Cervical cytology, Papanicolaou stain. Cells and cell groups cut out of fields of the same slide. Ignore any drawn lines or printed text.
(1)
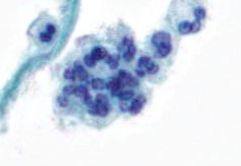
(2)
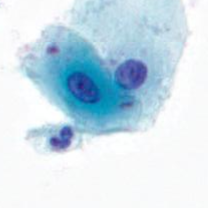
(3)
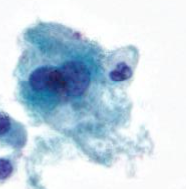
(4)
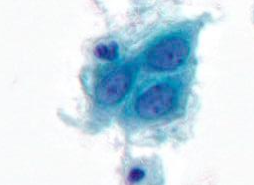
{"image_1": "neutrophil(s)", "image_2": "squamous metaplasia", "image_3": "ASC-US", "image_4": "squamous metaplasia"}